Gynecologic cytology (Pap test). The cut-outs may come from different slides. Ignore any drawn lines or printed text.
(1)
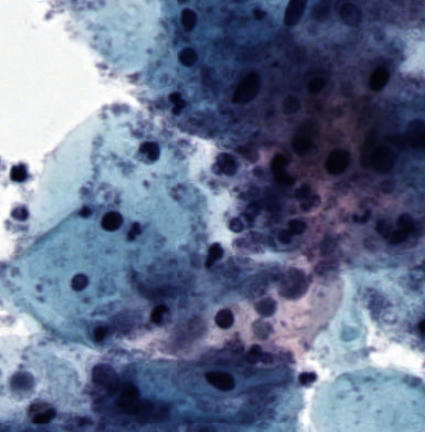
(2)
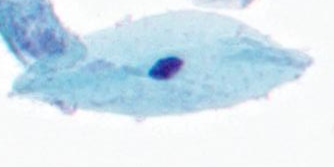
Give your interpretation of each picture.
Image 1: shift in flora suggestive of bacterial vaginosis
Image 2: superficial squamous cell(s)